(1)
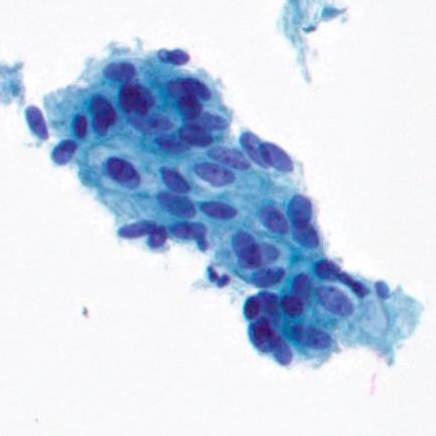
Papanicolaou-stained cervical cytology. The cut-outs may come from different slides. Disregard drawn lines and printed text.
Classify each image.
Seen here: parabasal cell(s) (category: normal cellular component).
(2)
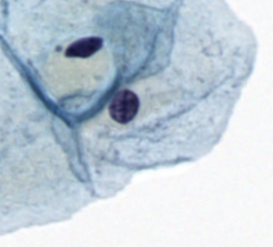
Interpretation: intermediate squamous cell(s).
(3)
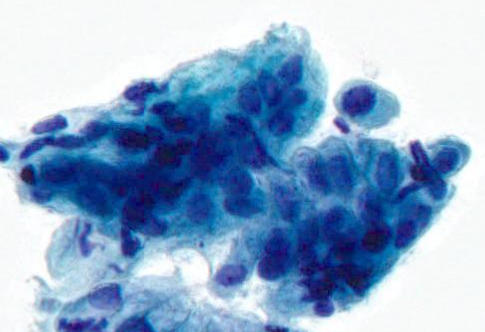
This shows atypical glandular cells, favor neoplastic.
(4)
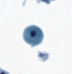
Interpretation: squamous metaplasia.
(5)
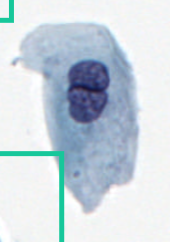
This shows LSIL.
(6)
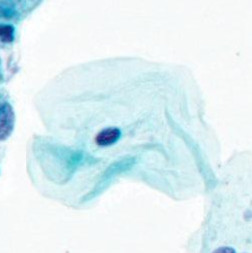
Superficial squamous cell(s). Category: normal cellular component.